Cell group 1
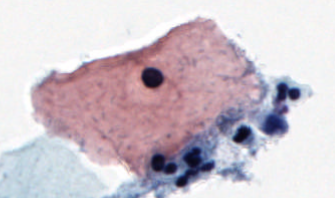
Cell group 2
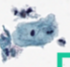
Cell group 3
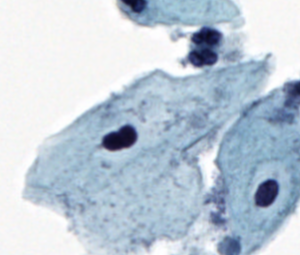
Cervical Pap test under the microscope.
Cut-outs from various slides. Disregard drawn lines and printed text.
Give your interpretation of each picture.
Cell group 1: superficial squamous cell(s)
Cell group 2: superficial squamous cell(s)
Cell group 3: intermediate squamous cell(s)